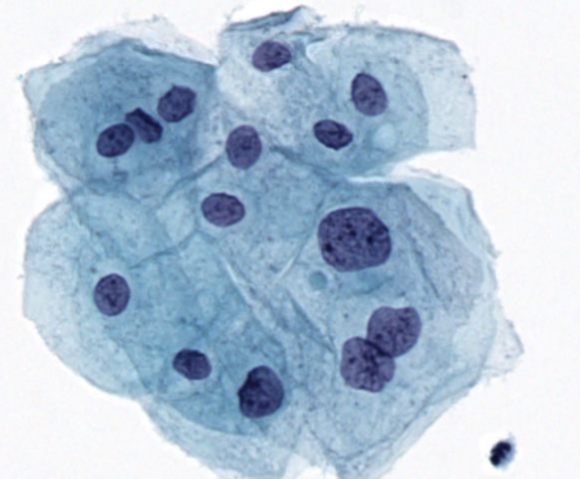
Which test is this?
Cervical cytology, Papanicolaou stain.
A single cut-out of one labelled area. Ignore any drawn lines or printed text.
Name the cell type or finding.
Read as ASC-US.